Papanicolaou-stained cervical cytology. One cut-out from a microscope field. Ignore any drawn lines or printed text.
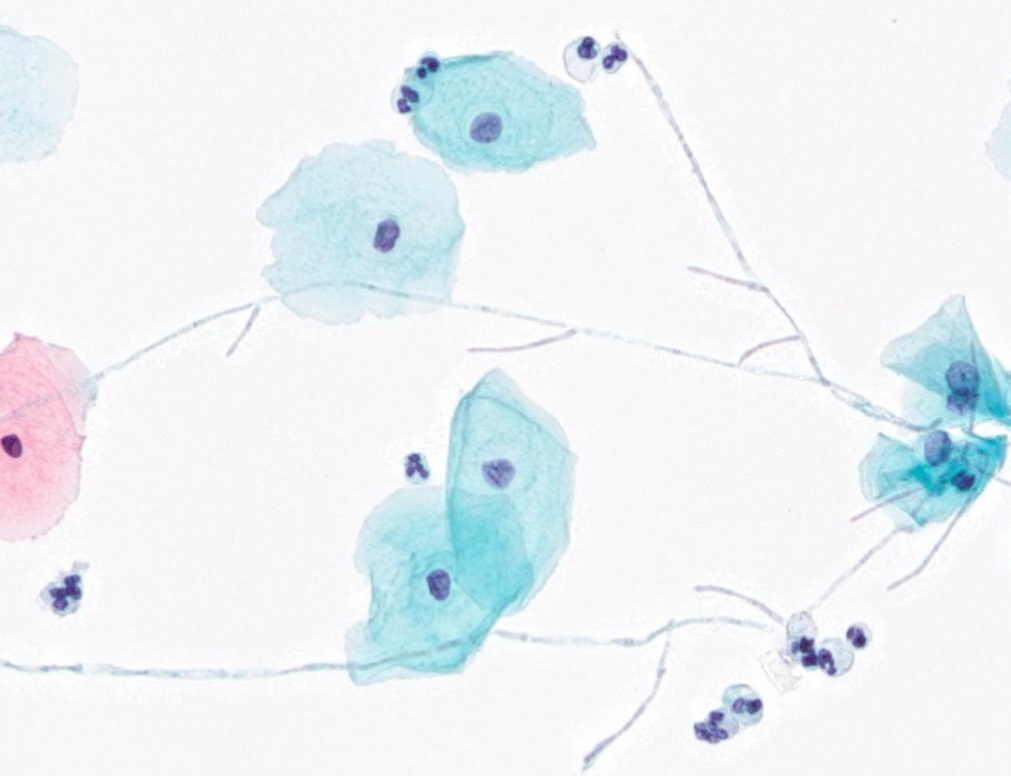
Candida spp.